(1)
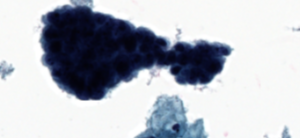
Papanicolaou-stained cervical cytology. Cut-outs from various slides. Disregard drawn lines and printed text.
{"finding": "endocervical cell(s)", "category": "normal cellular component"}
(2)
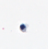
{"finding": "neutrophil(s)"}
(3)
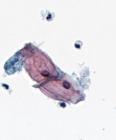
{"finding": "keratotic change", "category": "non-neoplastic finding"}
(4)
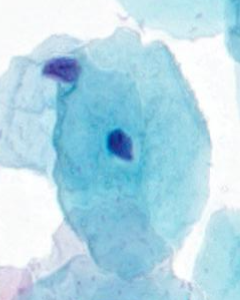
{"finding": "intermediate squamous cell(s)", "category": "normal cellular component"}
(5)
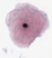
{"finding": "superficial squamous cell(s)", "category": "normal cellular component"}
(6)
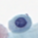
{"finding": "ASC-US", "category": "epithelial cell abnormality, squamous"}